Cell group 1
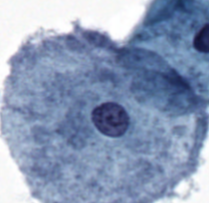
Cervical cytology, Papanicolaou stain.
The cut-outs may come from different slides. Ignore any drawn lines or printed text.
Finding: Gardnerella vaginalis (shift in flora suggestive of bacterial vaginosis)
Category: organism
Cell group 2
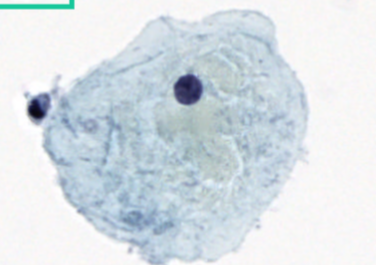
Finding: intermediate squamous cell(s)
Category: normal cellular component
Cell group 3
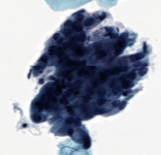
Finding: endocervical glandular cell(s)
Category: normal cellular component
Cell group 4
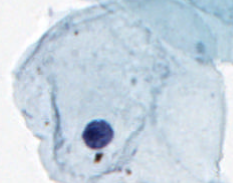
Finding: superficial squamous cell(s)
Category: normal cellular component